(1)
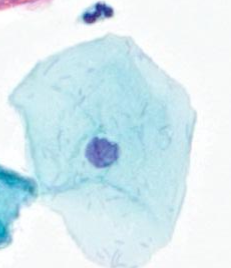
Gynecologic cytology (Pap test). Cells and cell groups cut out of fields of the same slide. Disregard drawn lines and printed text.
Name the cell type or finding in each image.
Seen here: intermediate squamous cell(s) (category: normal cellular component).
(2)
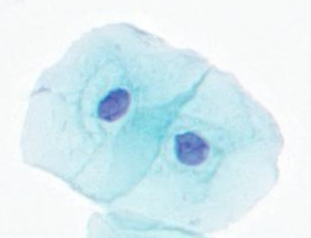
Intermediate squamous cell(s). Category: normal cellular component.
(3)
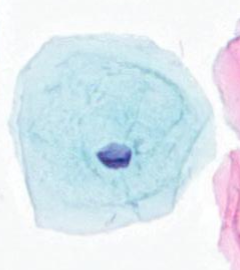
Intermediate squamous cell(s).
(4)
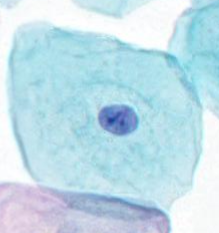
Read as intermediate squamous cell(s).
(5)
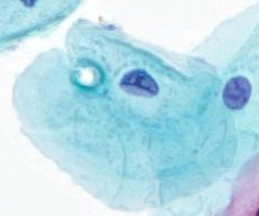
Interpretation: intermediate squamous cell(s).